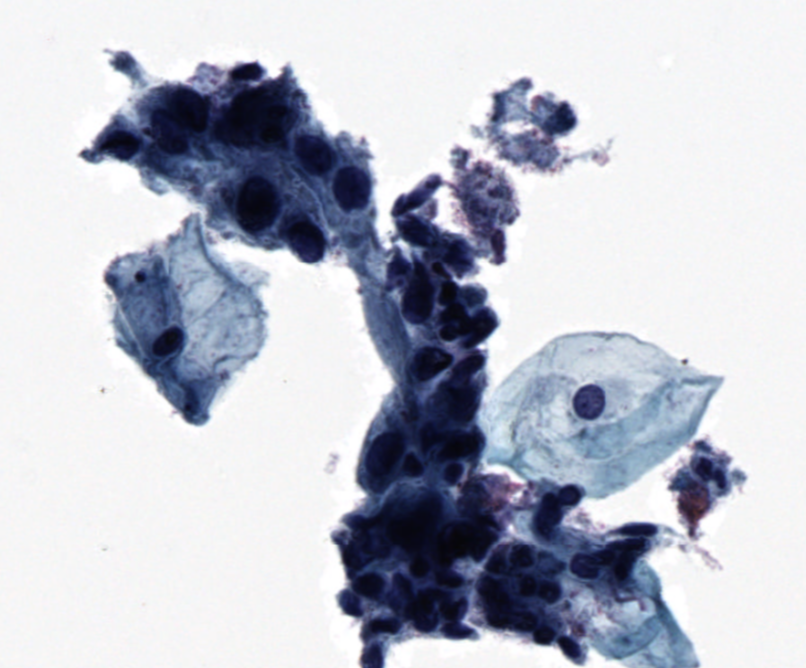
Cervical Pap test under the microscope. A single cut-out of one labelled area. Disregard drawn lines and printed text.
Interpretation: atypical endocervical cells, not otherwise specified.